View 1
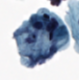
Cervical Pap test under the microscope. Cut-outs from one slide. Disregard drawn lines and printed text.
Gardnerella vaginalis.
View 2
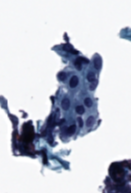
Squamous metaplasia. Category: non-neoplastic finding.
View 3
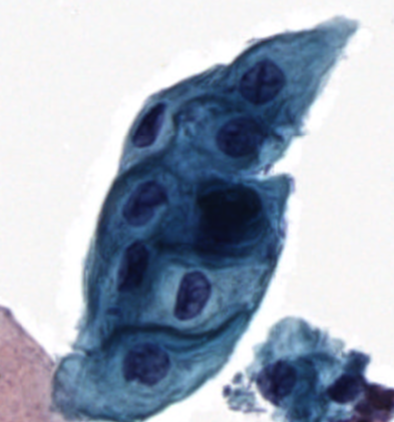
Atypical squamous cells of undetermined significance (ASC-US).